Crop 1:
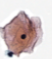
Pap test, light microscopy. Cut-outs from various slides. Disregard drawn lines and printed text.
Finding: superficial squamous cell(s)
Category: normal cellular component
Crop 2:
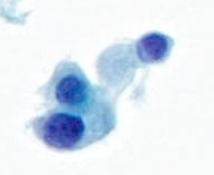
Finding: squamous metaplasia
Category: non-neoplastic finding
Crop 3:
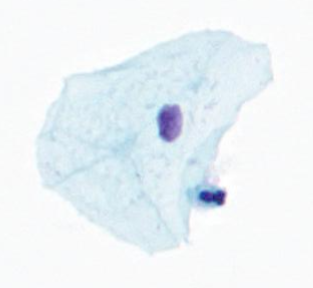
Finding: intermediate squamous cell(s)
Category: normal cellular component
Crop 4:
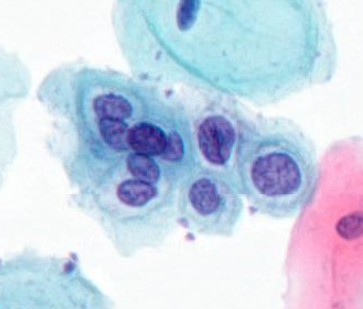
Finding: ASC-H
Category: epithelial cell abnormality, squamous